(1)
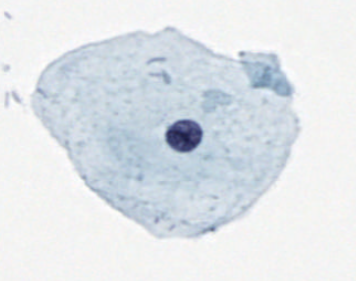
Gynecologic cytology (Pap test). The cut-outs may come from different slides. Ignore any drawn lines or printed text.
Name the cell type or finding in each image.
Intermediate squamous cell(s). Category: normal cellular component.
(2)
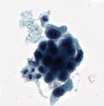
Interpretation: high-grade squamous intraepithelial lesion (HSIL).